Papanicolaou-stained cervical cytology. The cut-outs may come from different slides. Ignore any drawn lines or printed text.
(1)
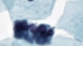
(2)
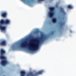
Image 1: endocervical cell(s)
Image 2: atypical squamous cells, cannot exclude HSIL (ASC-H)